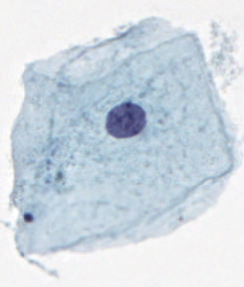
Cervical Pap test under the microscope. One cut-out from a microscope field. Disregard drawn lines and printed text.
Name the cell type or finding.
The finding here is intermediate squamous cell(s).